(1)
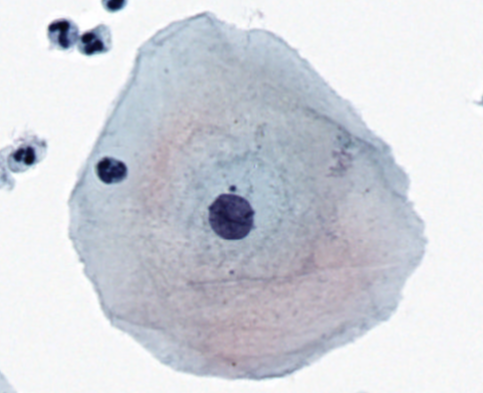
Cervical Pap test under the microscope.
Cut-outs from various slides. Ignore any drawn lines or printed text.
Interpretation: intermediate squamous cell(s).
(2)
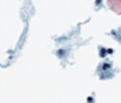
The finding here is Trichomonas vaginalis.
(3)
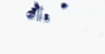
Polymorphonuclear neutrophil(s).